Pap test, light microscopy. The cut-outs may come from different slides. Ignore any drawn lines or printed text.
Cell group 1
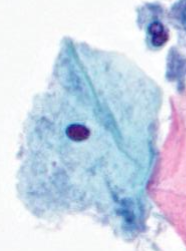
Seen here: Gardnerella vaginalis (category: organism).
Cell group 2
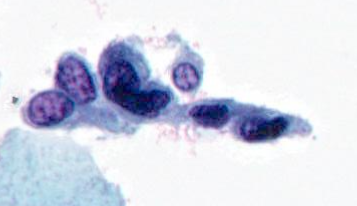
Read as HSIL.
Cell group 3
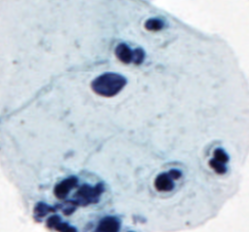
This shows superficial squamous cell(s).
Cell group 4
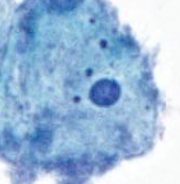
ASC-US. Category: epithelial cell abnormality, squamous.